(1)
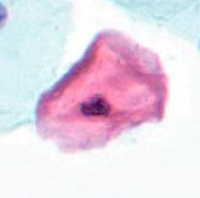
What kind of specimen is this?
Gynecologic cytology (Pap test).
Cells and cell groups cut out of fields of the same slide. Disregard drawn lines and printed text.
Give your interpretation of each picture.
Superficial squamous cell(s). Category: normal cellular component.
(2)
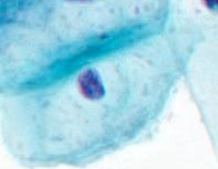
The finding here is superficial squamous cell(s).
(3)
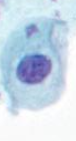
Seen here: squamous metaplasia (category: non-neoplastic finding).